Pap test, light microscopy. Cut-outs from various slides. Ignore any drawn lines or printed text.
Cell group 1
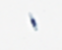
Finding: endocervical cell(s)
Category: normal cellular component
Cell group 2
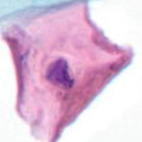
Finding: superficial squamous cell(s)
Category: normal cellular component
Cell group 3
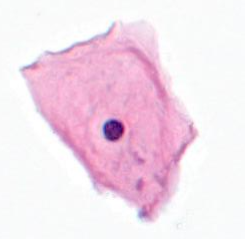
Finding: superficial squamous cell(s)
Category: normal cellular component
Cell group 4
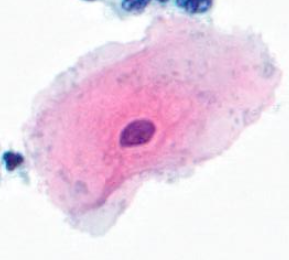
Finding: superficial squamous cell(s)
Category: normal cellular component
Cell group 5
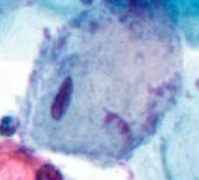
Finding: superficial squamous cell(s)
Category: normal cellular component
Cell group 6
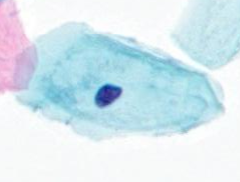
Finding: superficial squamous cell(s)
Category: normal cellular component
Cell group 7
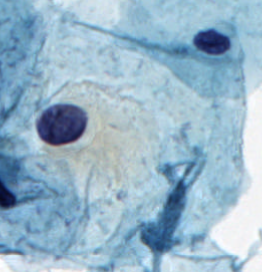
Finding: intermediate squamous cell(s)
Category: normal cellular component
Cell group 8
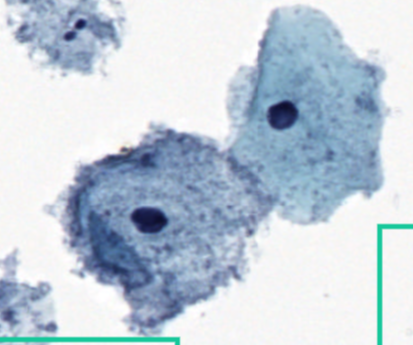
Finding: Gardnerella vaginalis (shift in flora suggestive of bacterial vaginosis)
Category: organism